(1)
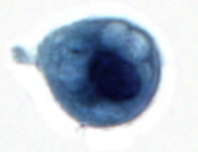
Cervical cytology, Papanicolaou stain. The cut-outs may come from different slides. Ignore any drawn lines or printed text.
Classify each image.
Histiocyte(s).
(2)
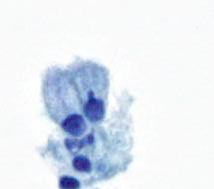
Endocervical glandular cell(s).
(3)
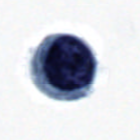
The finding here is atypical squamous cells, cannot exclude HSIL (ASC-H).
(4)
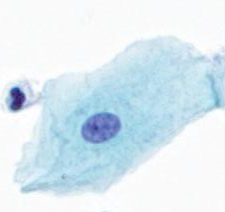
The finding here is intermediate squamous cell(s).
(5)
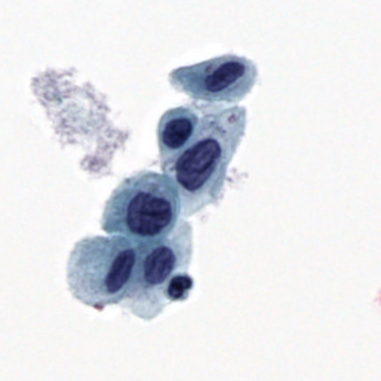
High-grade squamous intraepithelial lesion (HSIL).